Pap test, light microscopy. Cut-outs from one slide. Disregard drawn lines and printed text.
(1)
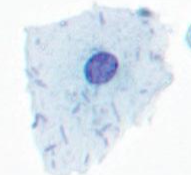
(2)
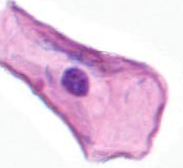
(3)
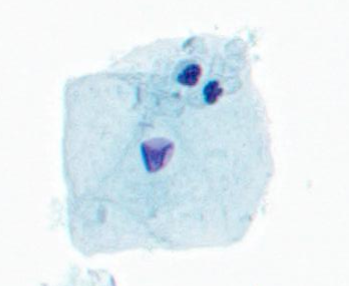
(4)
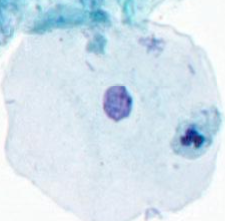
Image 1: intermediate squamous cell(s)
Image 2: superficial squamous cell(s)
Image 3: intermediate squamous cell(s)
Image 4: intermediate squamous cell(s)